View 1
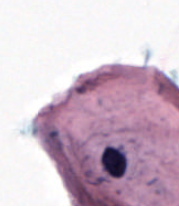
Pap test, light microscopy.
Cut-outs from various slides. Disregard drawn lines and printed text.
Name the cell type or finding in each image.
Interpretation: superficial squamous cell(s).
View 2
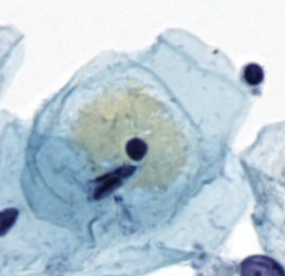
Interpretation: superficial squamous cell(s).
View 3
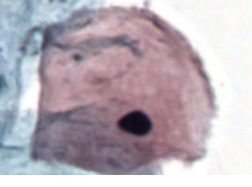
Seen here: superficial squamous cell(s) (category: normal cellular component).
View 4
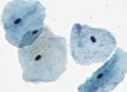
The finding here is superficial squamous cell(s).
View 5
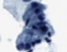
Endocervical glandular cell(s).